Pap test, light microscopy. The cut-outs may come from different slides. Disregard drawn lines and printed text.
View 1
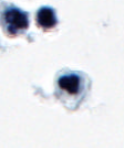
Polymorphonuclear neutrophil(s).
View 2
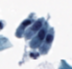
Seen here: endocervical glandular cell(s) (category: normal cellular component).
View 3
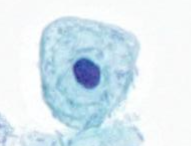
Seen here: atypical squamous cells of undetermined significance (ASC-US) (category: epithelial cell abnormality, squamous).
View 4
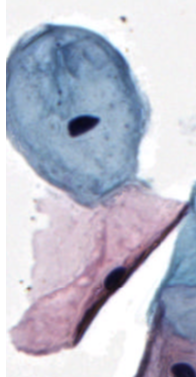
Superficial squamous cell(s).